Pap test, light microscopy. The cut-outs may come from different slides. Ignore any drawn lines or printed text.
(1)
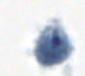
Interpretation: Trichomonas vaginalis.
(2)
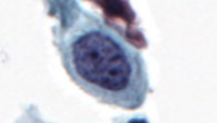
This shows ASC-H.
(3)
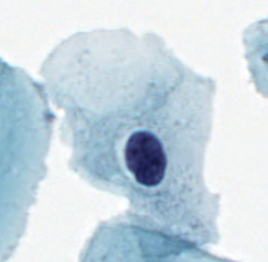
Intermediate squamous cell(s). Category: normal cellular component.